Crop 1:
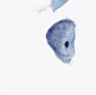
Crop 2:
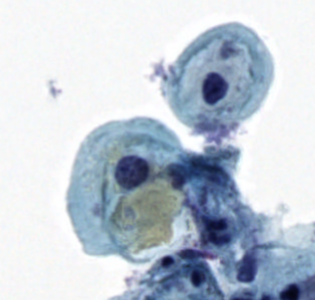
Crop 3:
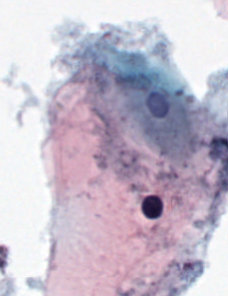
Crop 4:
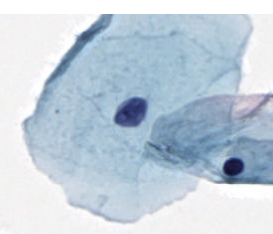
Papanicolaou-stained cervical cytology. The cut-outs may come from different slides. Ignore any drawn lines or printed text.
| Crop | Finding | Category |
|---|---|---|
| 1 | Gardnerella vaginalis | organism |
| 2 | parabasal cell(s) | normal cellular component |
| 3 | superficial squamous cell(s) | normal cellular component |
| 4 | intermediate squamous cell(s) | normal cellular component |